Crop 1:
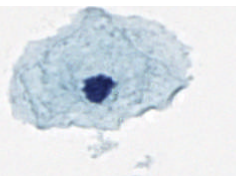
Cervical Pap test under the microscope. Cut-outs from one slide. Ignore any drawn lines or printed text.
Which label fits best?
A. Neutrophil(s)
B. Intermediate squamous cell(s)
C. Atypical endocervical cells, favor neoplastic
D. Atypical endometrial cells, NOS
B. Intermediate squamous cell(s)
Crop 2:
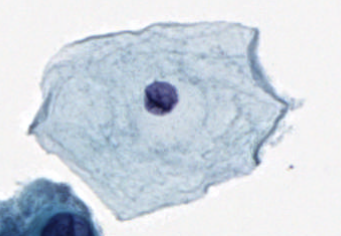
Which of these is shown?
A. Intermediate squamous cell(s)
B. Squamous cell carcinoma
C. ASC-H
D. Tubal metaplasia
A. Intermediate squamous cell(s)